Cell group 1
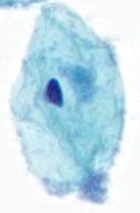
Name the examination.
Papanicolaou-stained cervical cytology.
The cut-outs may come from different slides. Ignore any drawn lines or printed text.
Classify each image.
Seen here: superficial squamous cell(s) (category: normal cellular component).
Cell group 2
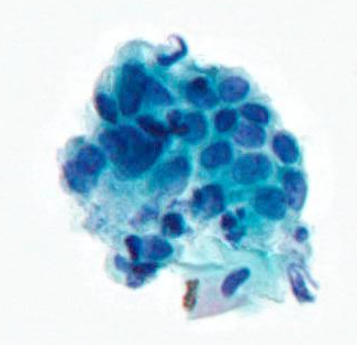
Endocervical glandular cell(s). Category: normal cellular component.
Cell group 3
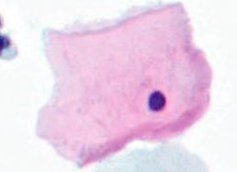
Seen here: superficial squamous cell(s) (category: normal cellular component).
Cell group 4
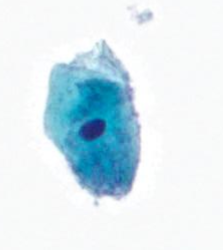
Gardnerella vaginalis (shift in flora suggestive of bacterial vaginosis).
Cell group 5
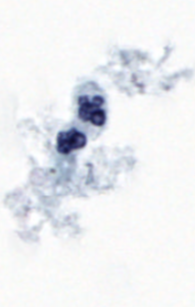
Interpretation: polymorphonuclear neutrophil(s).